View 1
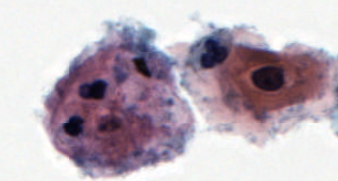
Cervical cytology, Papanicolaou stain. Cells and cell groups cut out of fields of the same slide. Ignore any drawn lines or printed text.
The finding here is Gardnerella vaginalis (shift in flora suggestive of bacterial vaginosis).
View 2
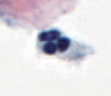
Read as polymorphonuclear neutrophil(s).
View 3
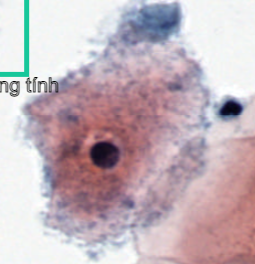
Gardnerella vaginalis (shift in flora suggestive of bacterial vaginosis).
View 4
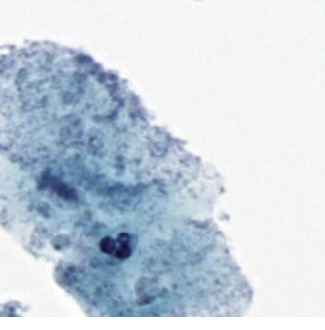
Read as Gardnerella vaginalis (shift in flora suggestive of bacterial vaginosis).
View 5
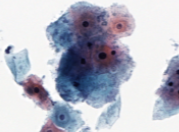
The finding here is Gardnerella vaginalis (shift in flora suggestive of bacterial vaginosis).